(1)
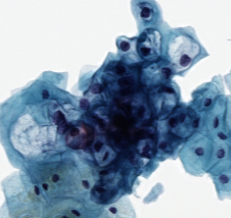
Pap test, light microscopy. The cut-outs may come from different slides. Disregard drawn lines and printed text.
This shows LSIL.
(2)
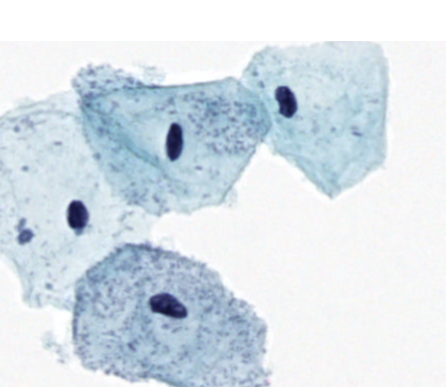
Seen here: intermediate squamous cell(s) (category: normal cellular component).